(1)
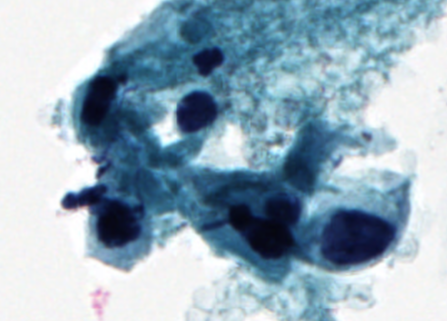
Cervical Pap test under the microscope.
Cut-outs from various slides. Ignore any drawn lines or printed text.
The finding here is high-grade squamous intraepithelial lesion (HSIL).
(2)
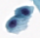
Squamous metaplasia.